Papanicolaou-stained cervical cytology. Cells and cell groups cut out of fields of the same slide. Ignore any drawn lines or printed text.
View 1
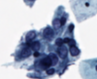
{"finding": "HSIL", "category": "epithelial cell abnormality, squamous"}
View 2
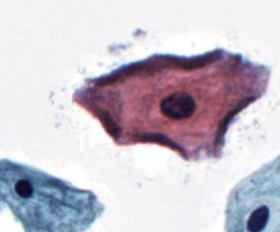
{"finding": "intermediate squamous cell(s)", "category": "normal cellular component"}
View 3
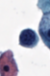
{"finding": "ASC-H", "category": "epithelial cell abnormality, squamous"}
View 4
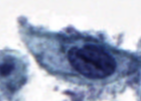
{"finding": "ASC-US", "category": "epithelial cell abnormality, squamous"}
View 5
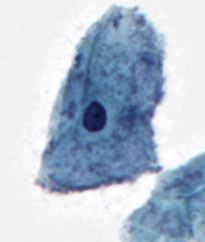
{"finding": "intermediate squamous cell(s)", "category": "normal cellular component"}